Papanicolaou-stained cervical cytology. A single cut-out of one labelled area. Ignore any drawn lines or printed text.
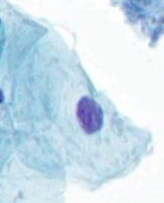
Interpretation: intermediate squamous cell(s).